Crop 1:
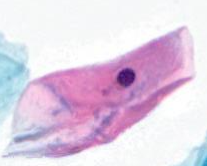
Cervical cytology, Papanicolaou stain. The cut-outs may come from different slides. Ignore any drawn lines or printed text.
Finding: superficial squamous cell(s)
Category: normal cellular component
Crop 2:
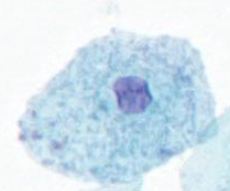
Finding: Gardnerella vaginalis (shift in flora suggestive of bacterial vaginosis)
Category: organism
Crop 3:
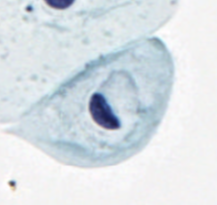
Finding: superficial squamous cell(s)
Category: normal cellular component
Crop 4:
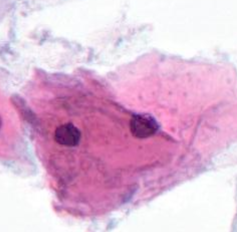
Finding: atypical squamous cells of undetermined significance (ASC-US)
Category: epithelial cell abnormality, squamous
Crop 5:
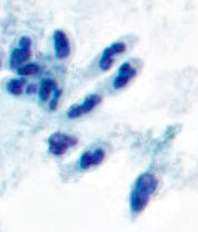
Finding: neutrophil(s)
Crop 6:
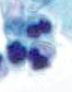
Finding: neutrophil(s)
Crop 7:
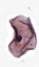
Finding: superficial squamous cell(s)
Category: normal cellular component
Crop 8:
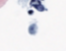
Finding: Trichomonas vaginalis
Category: organism